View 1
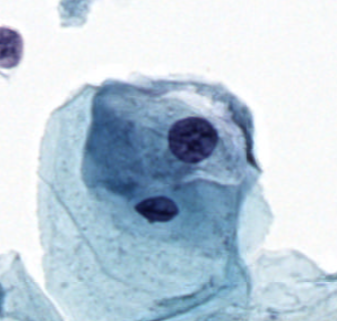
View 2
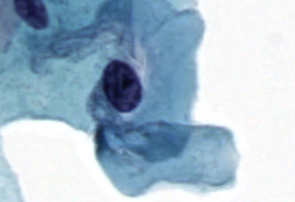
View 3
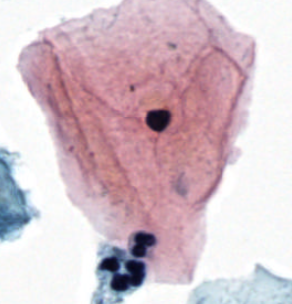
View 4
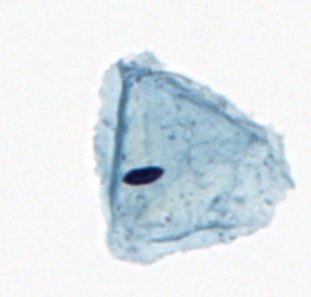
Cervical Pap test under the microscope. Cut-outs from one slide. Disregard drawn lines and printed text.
View 1: atypical squamous cells of undetermined significance (ASC-US)
View 2: atypical squamous cells of undetermined significance (ASC-US)
View 3: superficial squamous cell(s)
View 4: superficial squamous cell(s)